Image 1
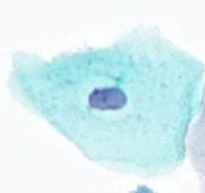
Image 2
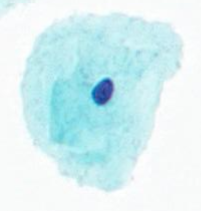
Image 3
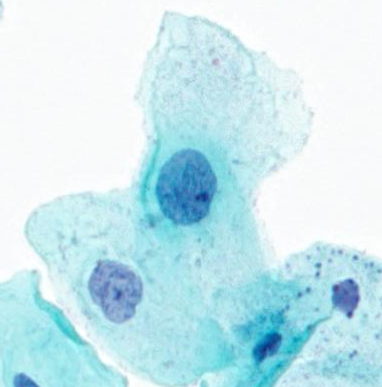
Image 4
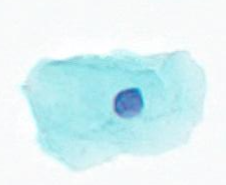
Cervical Pap test under the microscope.
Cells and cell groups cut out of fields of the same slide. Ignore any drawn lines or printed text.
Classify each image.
Image 1: intermediate squamous cell(s)
Image 2: superficial squamous cell(s)
Image 3: atypical squamous cells of undetermined significance (ASC-US)
Image 4: intermediate squamous cell(s)